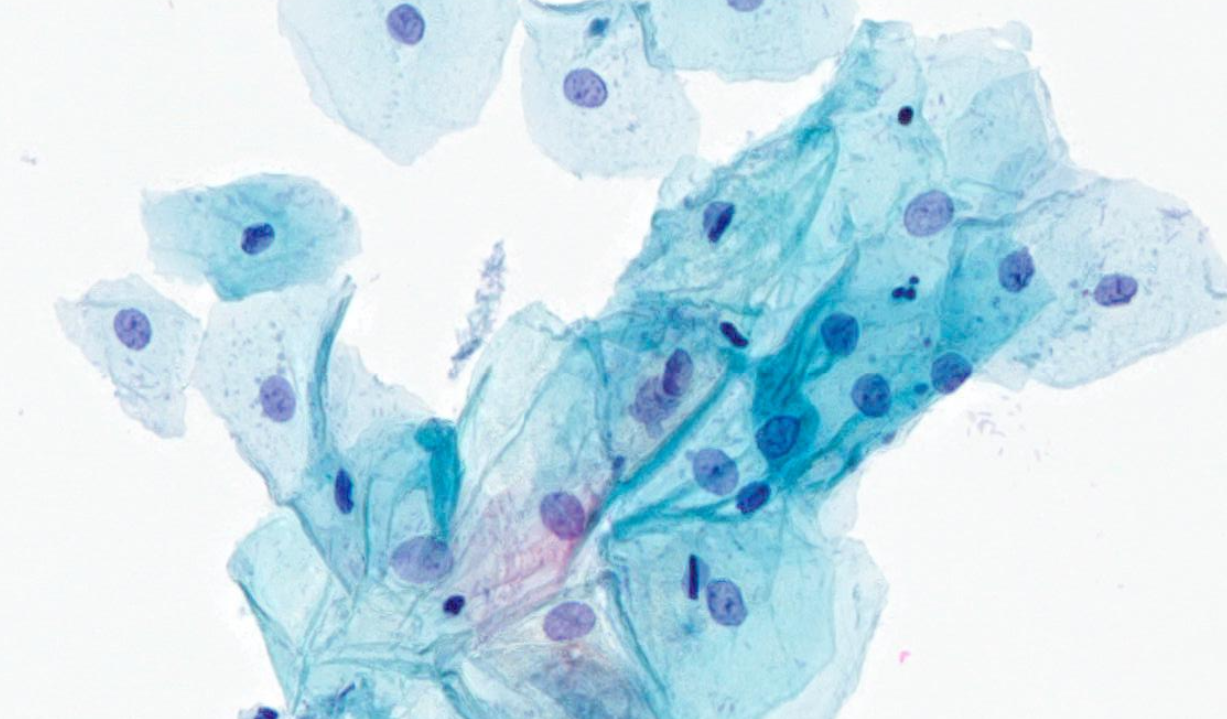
Gynecologic cytology (Pap test).
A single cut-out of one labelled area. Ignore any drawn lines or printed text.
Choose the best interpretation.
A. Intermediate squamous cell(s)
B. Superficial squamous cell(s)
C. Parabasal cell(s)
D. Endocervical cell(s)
A. Intermediate squamous cell(s)